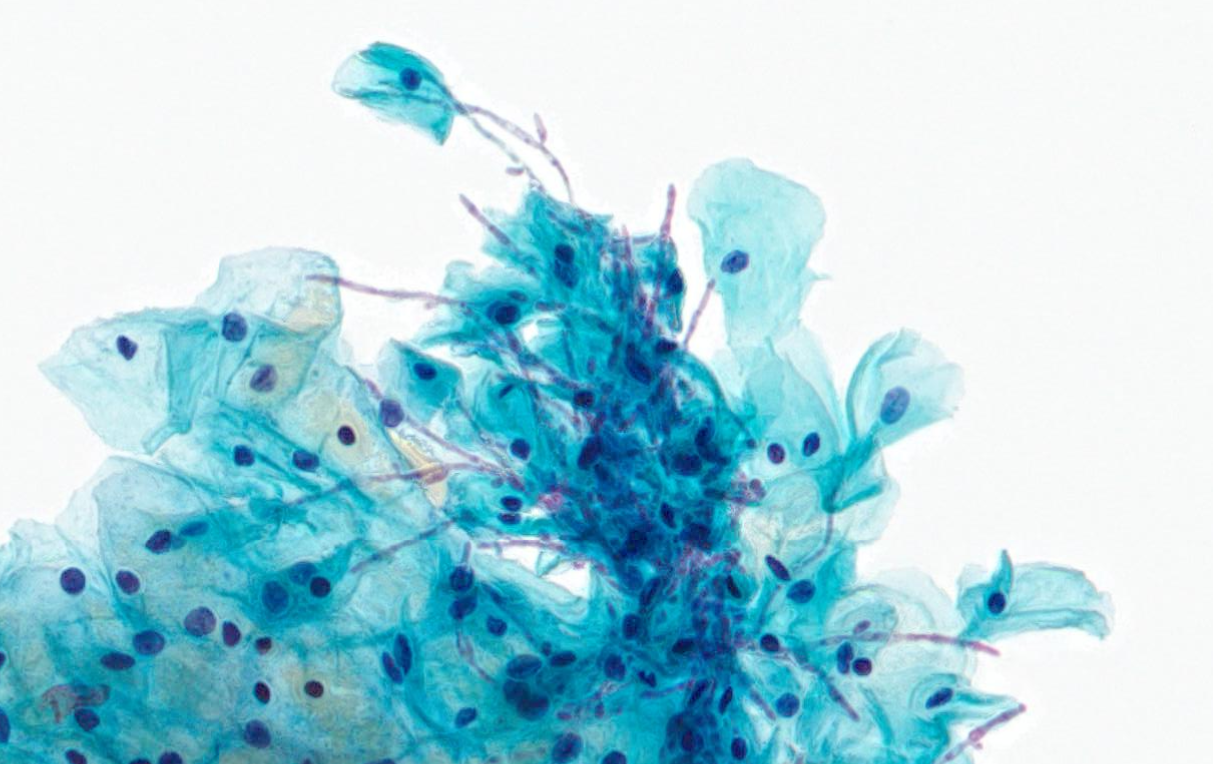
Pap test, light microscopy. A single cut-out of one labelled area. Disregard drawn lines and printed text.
The finding here is fungal organisms morphologically consistent with Candida spp.